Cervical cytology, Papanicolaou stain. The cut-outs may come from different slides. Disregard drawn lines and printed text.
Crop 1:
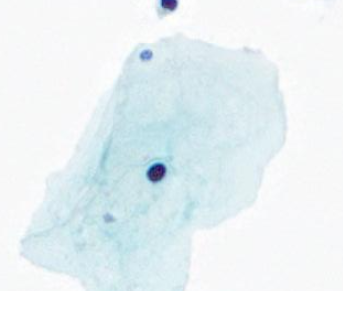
This shows superficial squamous cell(s).
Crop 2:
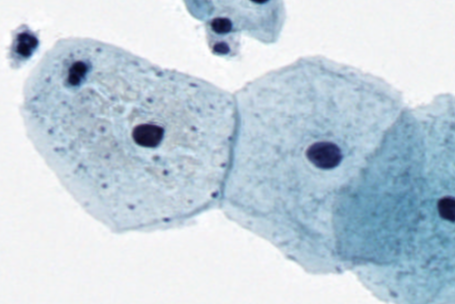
Superficial squamous cell(s). Category: normal cellular component.
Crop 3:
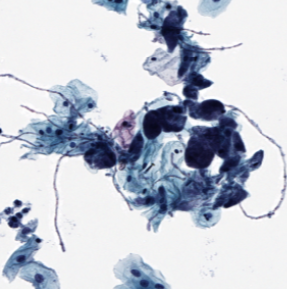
Read as fungal organisms morphologically consistent with Candida spp.
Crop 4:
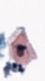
Keratotic change. Category: non-neoplastic finding.
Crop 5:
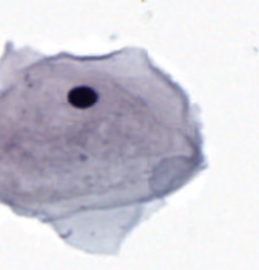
Read as superficial squamous cell(s).
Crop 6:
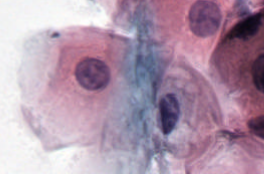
The finding here is intermediate squamous cell(s).
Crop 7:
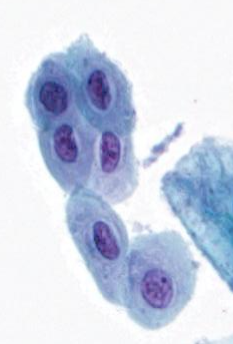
Seen here: squamous metaplasia (category: non-neoplastic finding).
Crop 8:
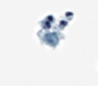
This shows Trichomonas vaginalis.